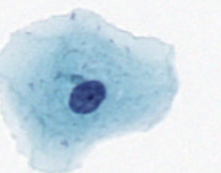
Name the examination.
Gynecologic cytology (Pap test).
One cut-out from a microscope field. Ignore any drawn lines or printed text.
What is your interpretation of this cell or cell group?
The finding here is intermediate squamous cell(s).